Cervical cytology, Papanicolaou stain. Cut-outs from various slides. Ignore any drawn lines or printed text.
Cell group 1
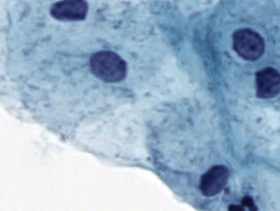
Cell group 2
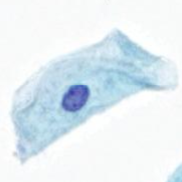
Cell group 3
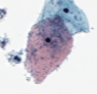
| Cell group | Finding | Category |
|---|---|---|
| 1 | intermediate squamous cell(s) | normal cellular component |
| 2 | intermediate squamous cell(s) | normal cellular component |
| 3 | superficial squamous cell(s) | normal cellular component |